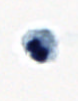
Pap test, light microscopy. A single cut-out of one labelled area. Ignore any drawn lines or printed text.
Finding: polymorphonuclear neutrophil(s)